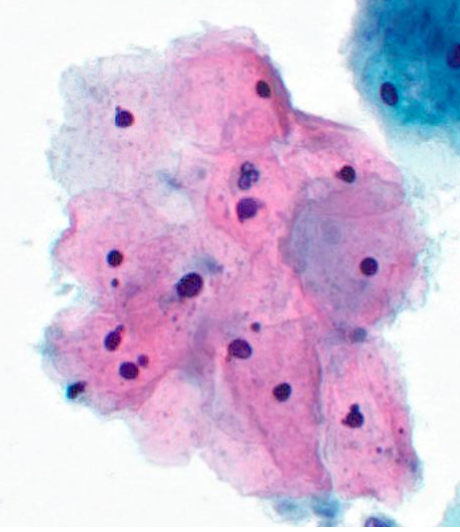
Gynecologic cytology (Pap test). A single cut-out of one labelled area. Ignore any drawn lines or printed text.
The finding here is superficial squamous cell(s).